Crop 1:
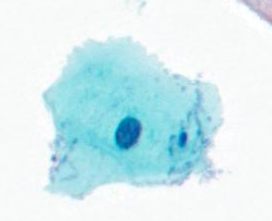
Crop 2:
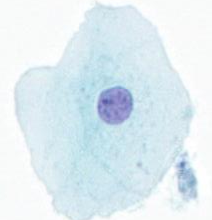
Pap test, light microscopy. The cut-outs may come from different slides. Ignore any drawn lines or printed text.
Crop 1: intermediate squamous cell(s)
Crop 2: intermediate squamous cell(s)